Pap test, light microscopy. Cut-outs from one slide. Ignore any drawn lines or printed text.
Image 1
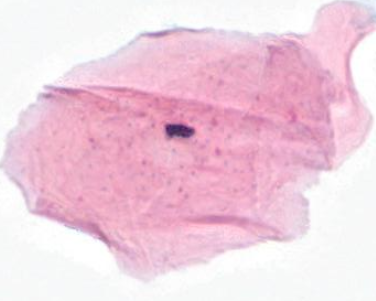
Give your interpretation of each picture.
The finding here is superficial squamous cell(s).
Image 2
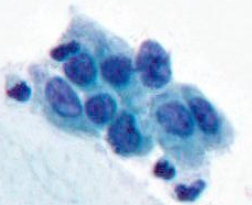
This shows endocervical glandular cell(s).
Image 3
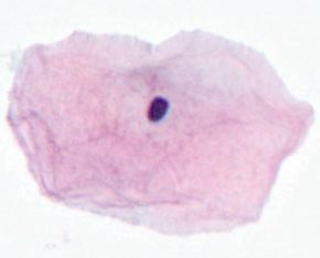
The finding here is superficial squamous cell(s).
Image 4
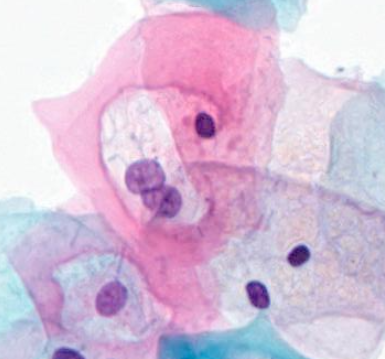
LSIL.